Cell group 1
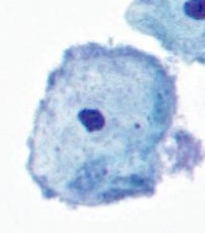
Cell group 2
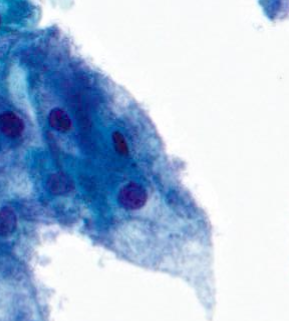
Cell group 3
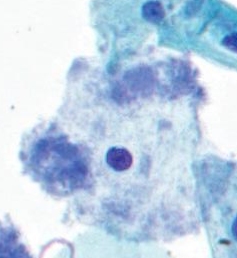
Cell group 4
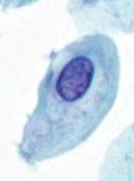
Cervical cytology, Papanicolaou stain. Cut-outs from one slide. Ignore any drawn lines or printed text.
Cell group 1: shift in flora suggestive of bacterial vaginosis
Cell group 2: shift in flora suggestive of bacterial vaginosis
Cell group 3: shift in flora suggestive of bacterial vaginosis
Cell group 4: squamous metaplasia